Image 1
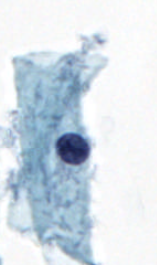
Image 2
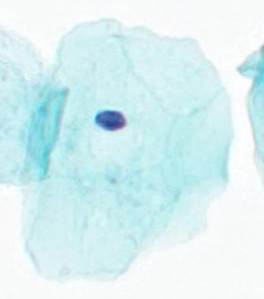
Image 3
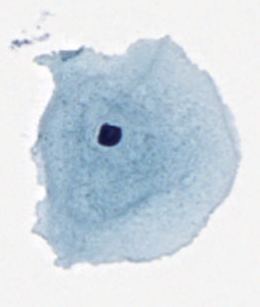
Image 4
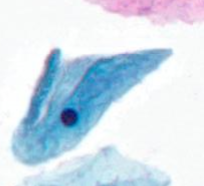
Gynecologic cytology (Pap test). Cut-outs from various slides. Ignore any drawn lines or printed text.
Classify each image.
Image 1: intermediate squamous cell(s)
Image 2: superficial squamous cell(s)
Image 3: superficial squamous cell(s)
Image 4: superficial squamous cell(s)